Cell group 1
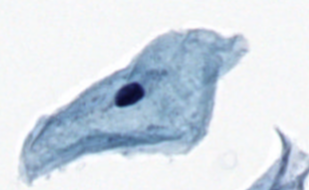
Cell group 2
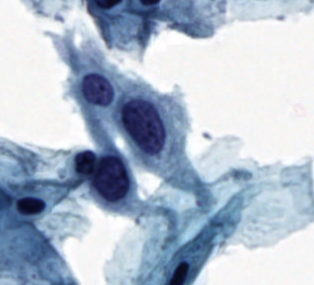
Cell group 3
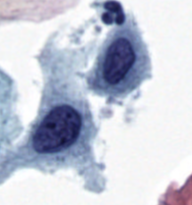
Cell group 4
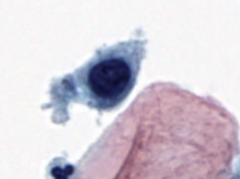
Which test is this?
Cervical Pap test under the microscope.
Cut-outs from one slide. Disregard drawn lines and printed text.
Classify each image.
Cell group 1: intermediate squamous cell(s)
Cell group 2: squamous metaplasia
Cell group 3: squamous metaplasia
Cell group 4: squamous metaplasia